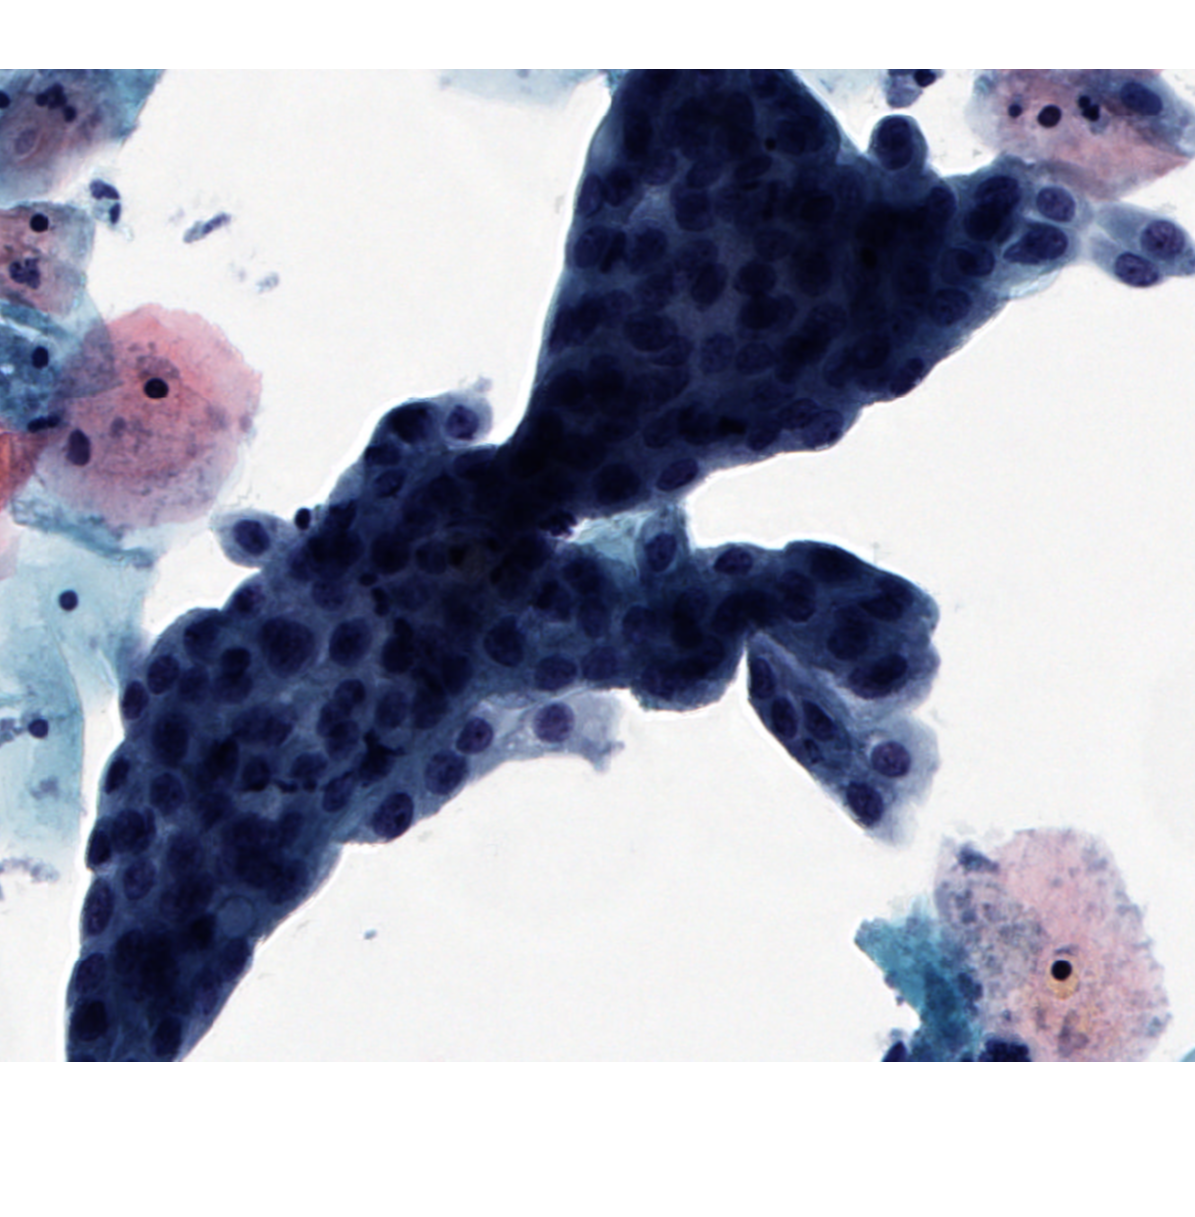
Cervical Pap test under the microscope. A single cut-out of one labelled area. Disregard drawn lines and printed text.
{"finding": "endocervical cell(s)", "category": "normal cellular component"}